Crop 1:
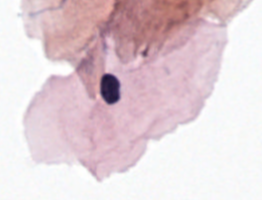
Gynecologic cytology (Pap test).
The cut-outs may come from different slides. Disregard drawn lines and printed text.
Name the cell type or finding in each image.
The finding here is superficial squamous cell(s).
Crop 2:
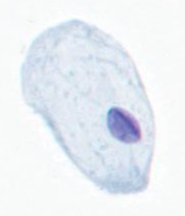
The finding here is intermediate squamous cell(s).
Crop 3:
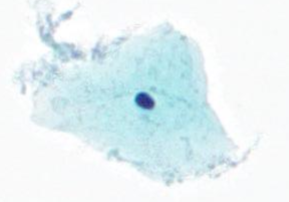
Read as superficial squamous cell(s).
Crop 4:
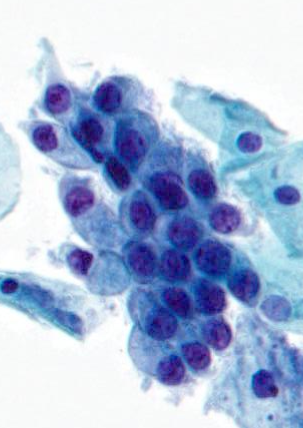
Interpretation: endocervical cell(s).
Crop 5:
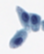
Seen here: squamous metaplasia (category: non-neoplastic finding).
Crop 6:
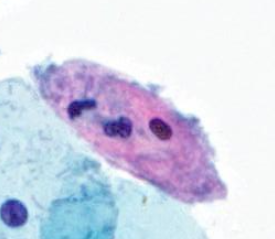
Read as superficial squamous cell(s).